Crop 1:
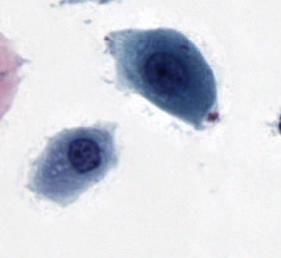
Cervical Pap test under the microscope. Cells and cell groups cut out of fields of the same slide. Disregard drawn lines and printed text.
Finding: squamous metaplasia
Category: non-neoplastic finding
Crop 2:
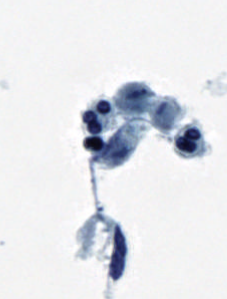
Finding: Trichomonas vaginalis
Category: organism